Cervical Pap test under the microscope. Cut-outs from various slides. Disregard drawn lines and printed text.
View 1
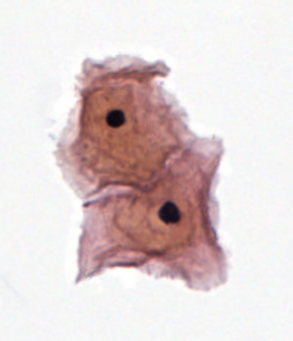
The finding here is superficial squamous cell(s).
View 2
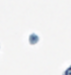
Read as Trichomonas vaginalis.
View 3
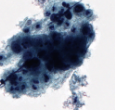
Atypical glandular cells, favor neoplastic. Category: epithelial cell abnormality, glandular.
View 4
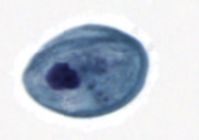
Interpretation: ASC-US.
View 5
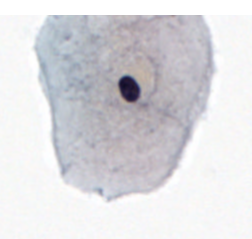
Read as superficial squamous cell(s).